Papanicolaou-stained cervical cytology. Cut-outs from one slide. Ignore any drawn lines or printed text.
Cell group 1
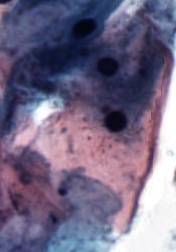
This shows superficial squamous cell(s).
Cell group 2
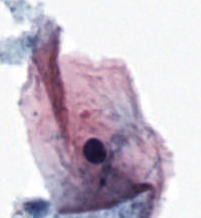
Seen here: superficial squamous cell(s) (category: normal cellular component).
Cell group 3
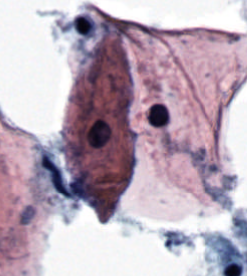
Read as superficial squamous cell(s).
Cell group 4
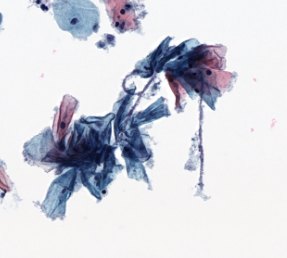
Fungal organisms morphologically consistent with Candida spp. Category: organism.
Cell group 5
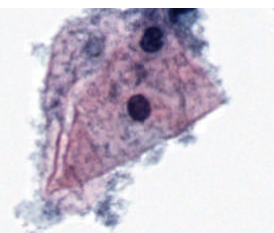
Interpretation: superficial squamous cell(s).